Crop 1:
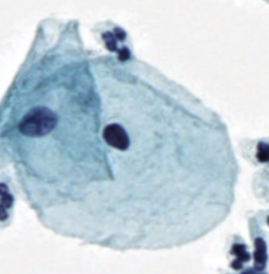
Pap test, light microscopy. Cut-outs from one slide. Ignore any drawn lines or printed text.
Finding: superficial squamous cell(s)
Category: normal cellular component
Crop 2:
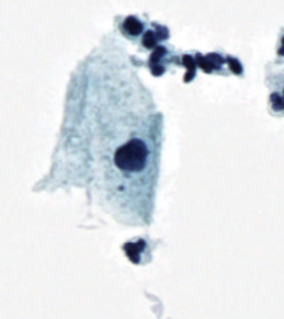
Finding: intermediate squamous cell(s)
Category: normal cellular component
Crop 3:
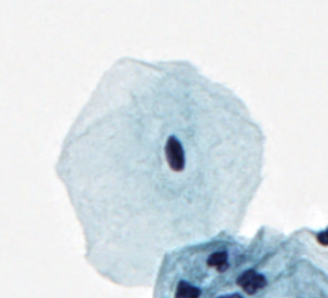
Finding: superficial squamous cell(s)
Category: normal cellular component
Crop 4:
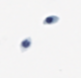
Finding: endocervical cell(s)
Category: normal cellular component